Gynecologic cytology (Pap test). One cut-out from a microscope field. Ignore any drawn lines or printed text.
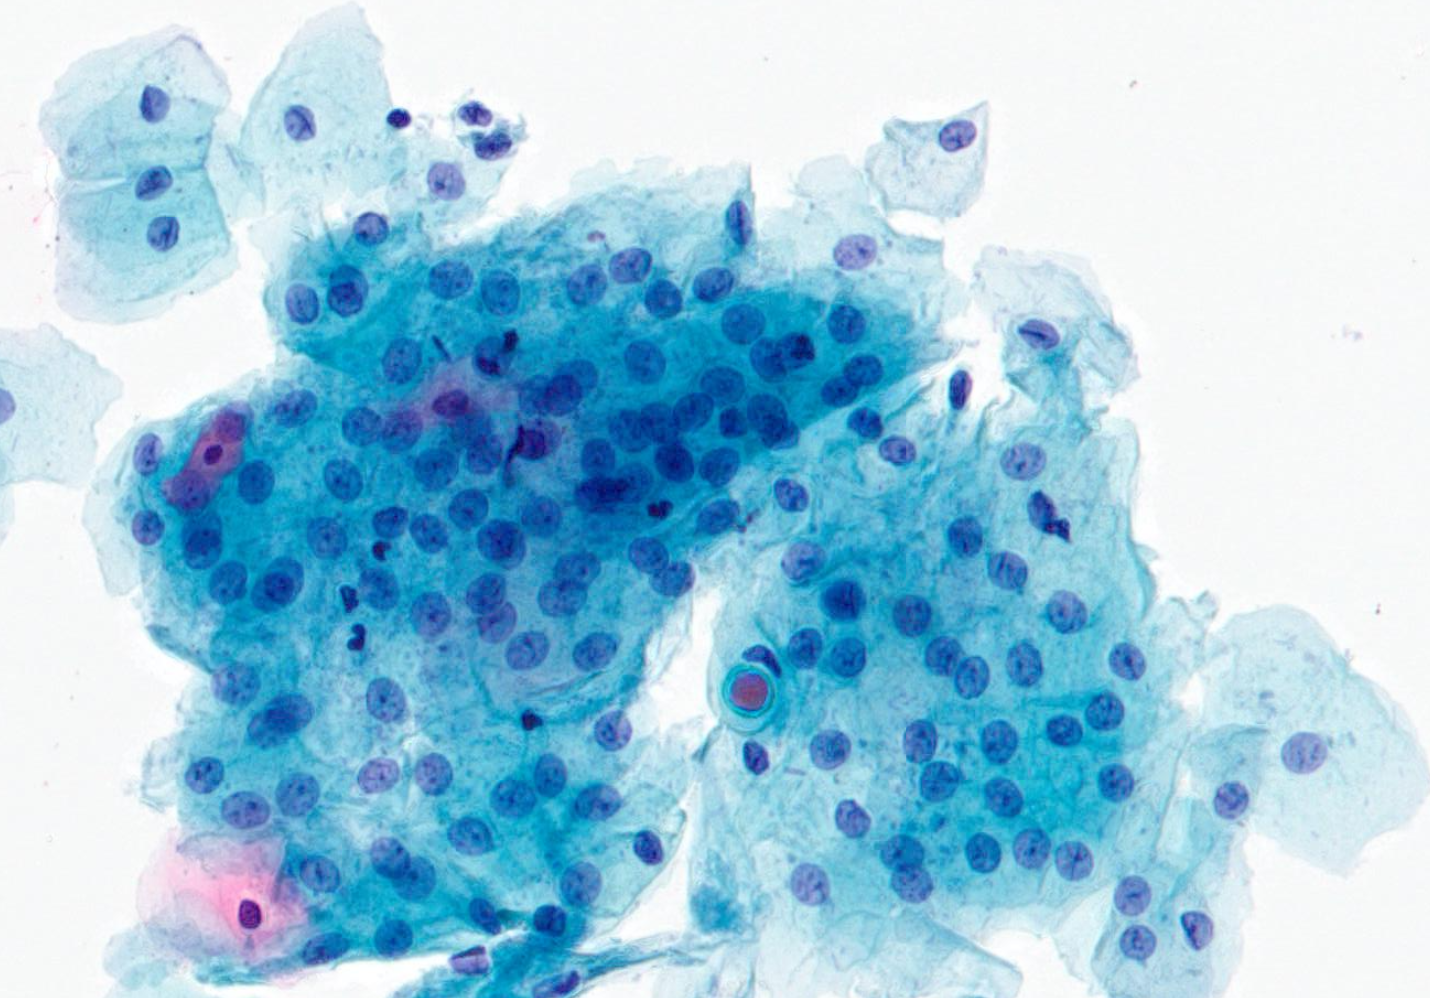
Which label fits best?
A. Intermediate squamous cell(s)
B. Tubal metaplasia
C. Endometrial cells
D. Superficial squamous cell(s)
A. Intermediate squamous cell(s)